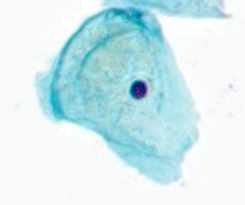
Papanicolaou-stained cervical cytology.
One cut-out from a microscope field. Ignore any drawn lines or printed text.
Superficial squamous cell(s).